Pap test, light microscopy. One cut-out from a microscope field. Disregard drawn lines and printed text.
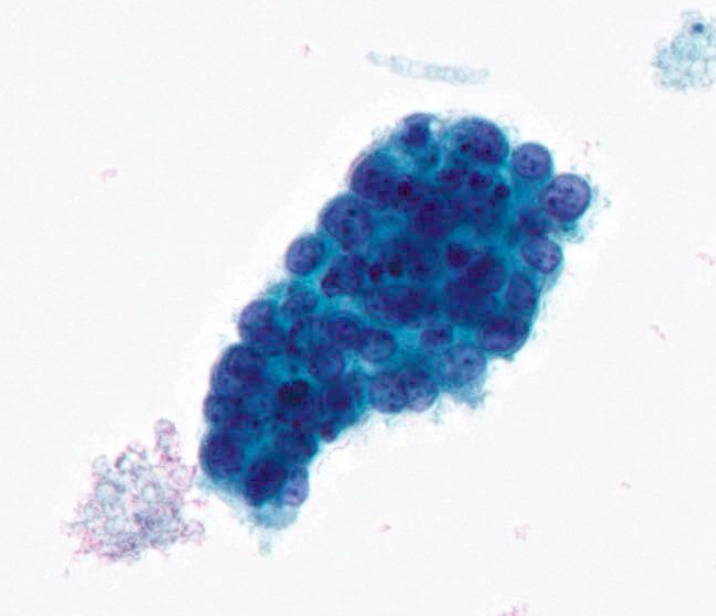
Seen here: endocervical cell(s) (category: normal cellular component).